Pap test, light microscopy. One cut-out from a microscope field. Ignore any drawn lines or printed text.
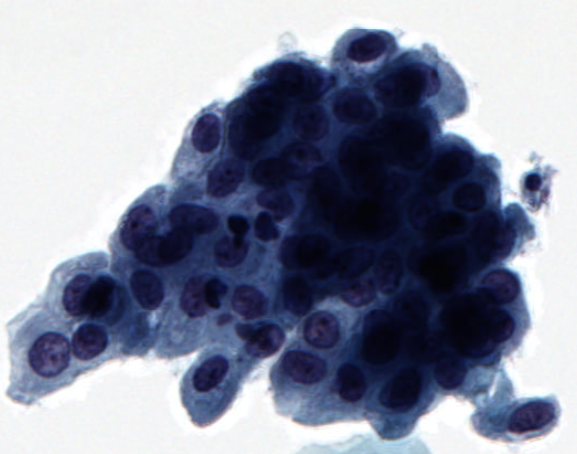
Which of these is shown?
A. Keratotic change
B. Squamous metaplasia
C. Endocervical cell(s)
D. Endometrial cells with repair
B. Squamous metaplasia